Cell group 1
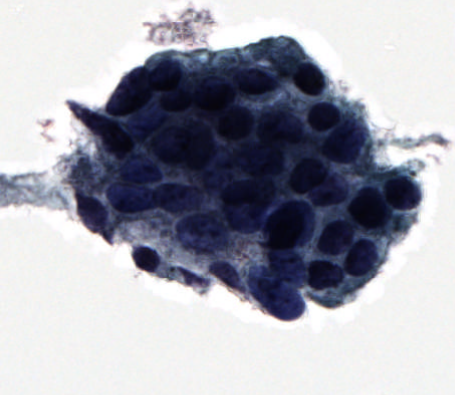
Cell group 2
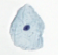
Gynecologic cytology (Pap test).
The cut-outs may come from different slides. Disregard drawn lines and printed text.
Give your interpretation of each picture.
Cell group 1: HSIL
Cell group 2: superficial squamous cell(s)